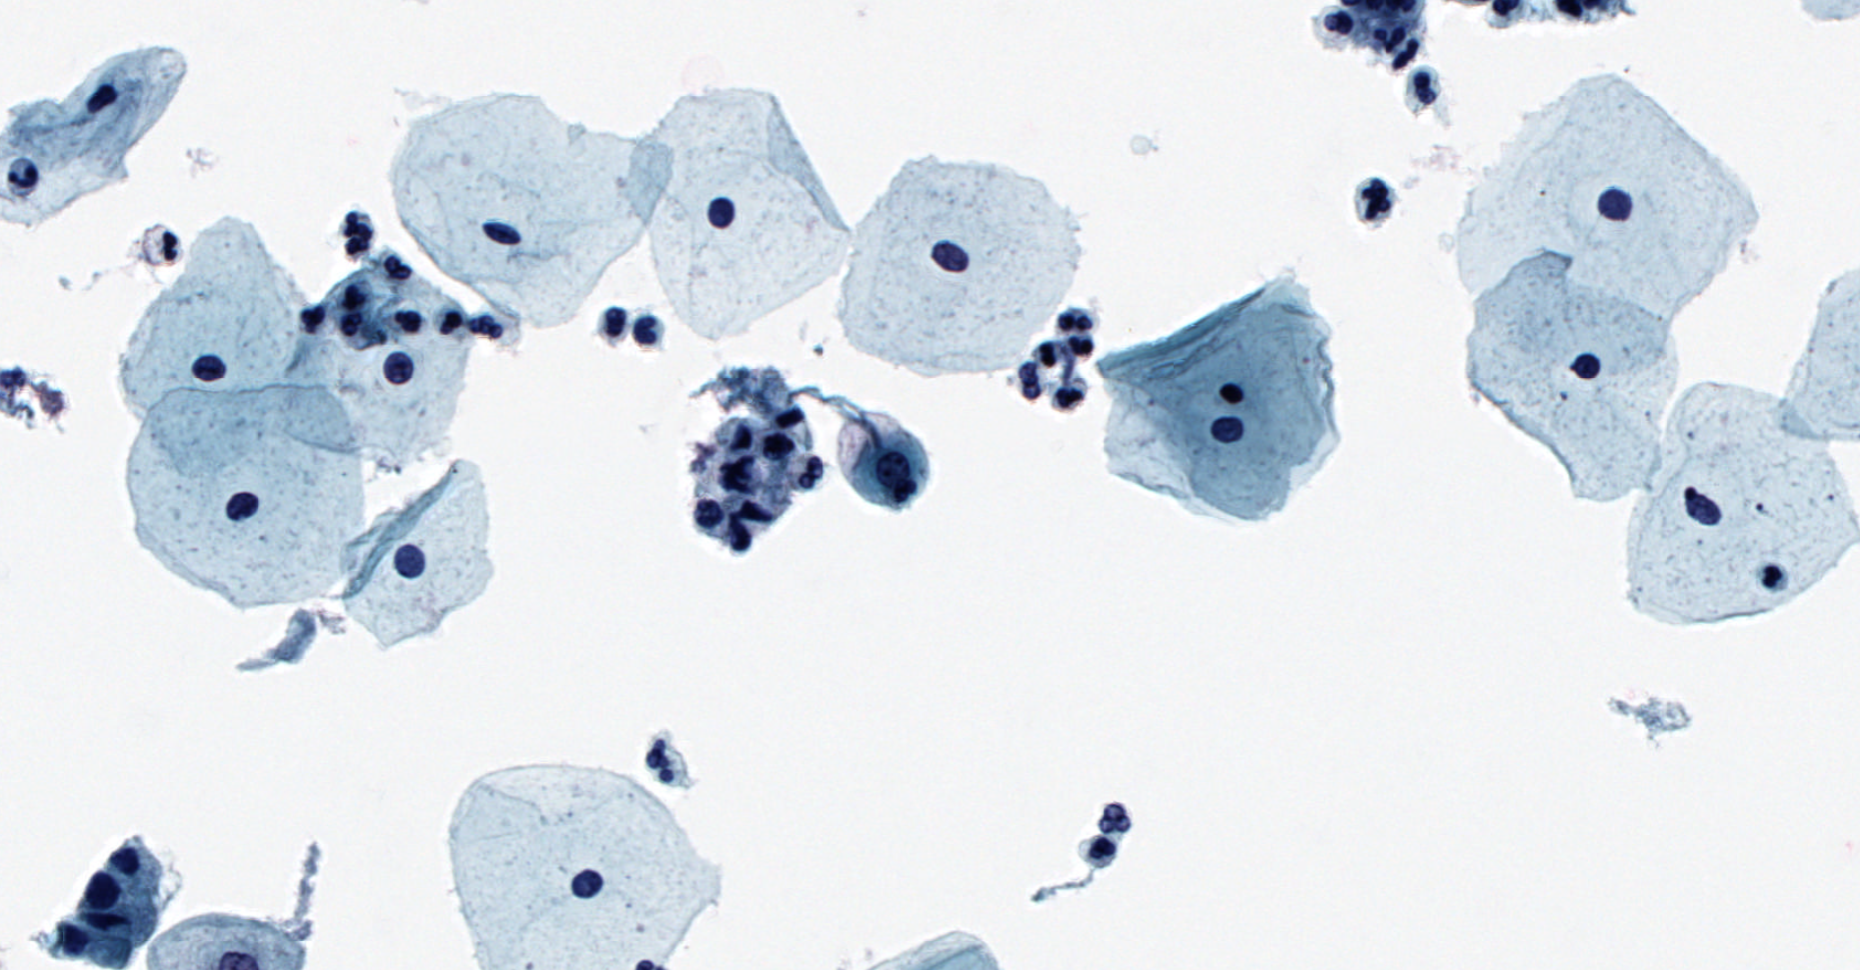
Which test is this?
Cervical cytology, Papanicolaou stain.
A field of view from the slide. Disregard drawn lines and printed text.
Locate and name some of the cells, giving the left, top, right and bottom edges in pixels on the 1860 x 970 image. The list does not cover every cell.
- left=127, top=213, right=557, bottom=678: intermediate squamous cell(s)
- left=422, top=742, right=824, bottom=970: superficial squamous cell(s)
- left=656, top=86, right=1167, bottom=381: intermediate squamous cell(s)
- left=822, top=389, right=1009, bottom=540: squamous metaplasia
- left=1064, top=777, right=1261, bottom=908: polymorphonuclear neutrophil(s)
- left=1484, top=90, right=1860, bottom=665: intermediate squamous cell(s)